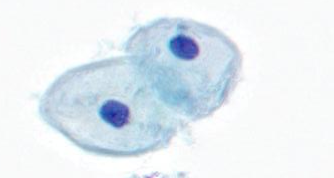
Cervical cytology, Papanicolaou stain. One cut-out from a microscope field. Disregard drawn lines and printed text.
The finding here is squamous cell(s) with a perinuclear halo.